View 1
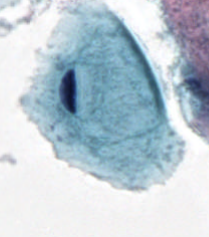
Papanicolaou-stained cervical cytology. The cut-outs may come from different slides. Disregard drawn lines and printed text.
Superficial squamous cell(s).
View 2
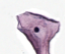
Superficial squamous cell(s).
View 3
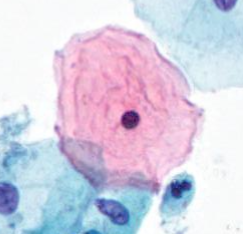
Interpretation: superficial squamous cell(s).
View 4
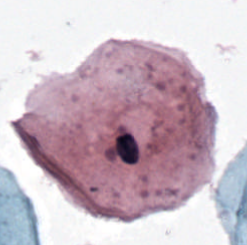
This shows superficial squamous cell(s).
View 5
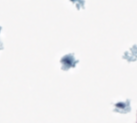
Seen here: Trichomonas vaginalis (category: organism).